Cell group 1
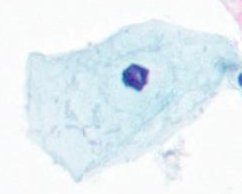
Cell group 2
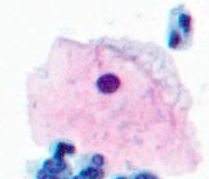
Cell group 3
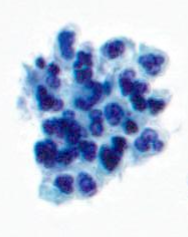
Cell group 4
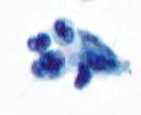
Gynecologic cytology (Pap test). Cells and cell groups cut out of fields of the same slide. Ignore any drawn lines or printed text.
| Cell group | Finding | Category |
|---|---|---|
| 1 | intermediate squamous cell(s) | normal cellular component |
| 2 | superficial squamous cell(s) | normal cellular component |
| 3 | polymorphonuclear neutrophil(s) | - |
| 4 | polymorphonuclear neutrophil(s) | - |